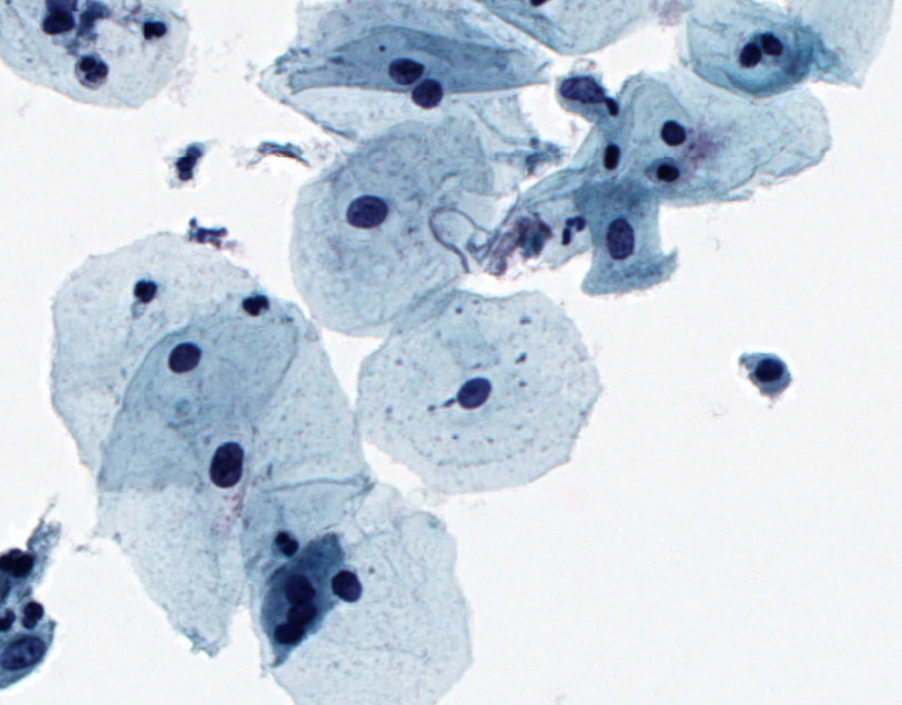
Cervical Pap test under the microscope.
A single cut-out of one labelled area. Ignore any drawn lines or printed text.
The finding here is intermediate squamous cell(s).